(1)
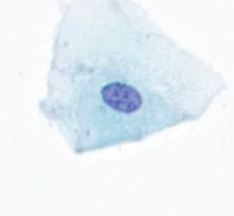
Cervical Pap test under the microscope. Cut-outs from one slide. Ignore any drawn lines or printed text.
Seen here: intermediate squamous cell(s) (category: normal cellular component).
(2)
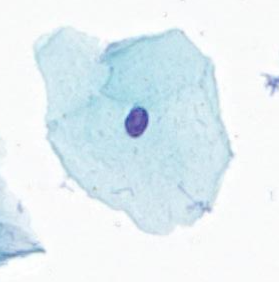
Intermediate squamous cell(s). Category: normal cellular component.